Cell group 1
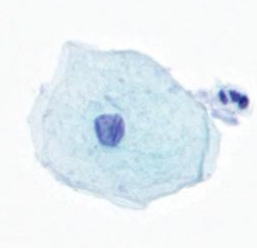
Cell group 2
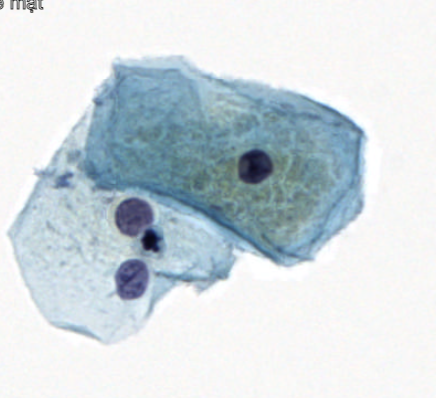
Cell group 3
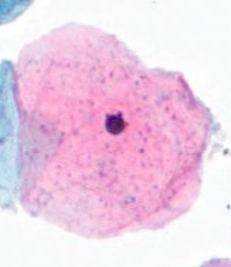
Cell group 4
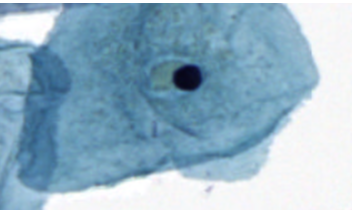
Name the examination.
Gynecologic cytology (Pap test).
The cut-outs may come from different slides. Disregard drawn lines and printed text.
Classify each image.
Cell group 1: intermediate squamous cell(s)
Cell group 2: intermediate squamous cell(s)
Cell group 3: superficial squamous cell(s)
Cell group 4: superficial squamous cell(s)